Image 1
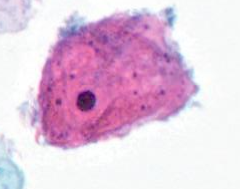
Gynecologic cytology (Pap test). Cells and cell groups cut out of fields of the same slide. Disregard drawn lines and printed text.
Finding: shift in flora suggestive of bacterial vaginosis
Category: organism
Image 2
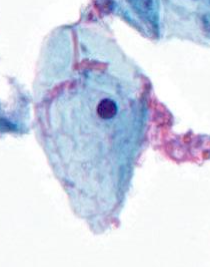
Finding: superficial squamous cell(s)
Category: normal cellular component
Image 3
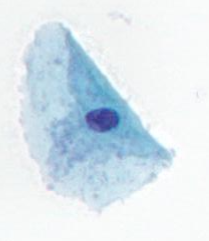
Finding: intermediate squamous cell(s)
Category: normal cellular component
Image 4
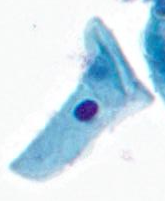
Finding: superficial squamous cell(s)
Category: normal cellular component
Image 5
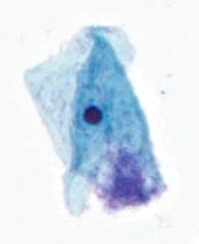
Finding: shift in flora suggestive of bacterial vaginosis
Category: organism
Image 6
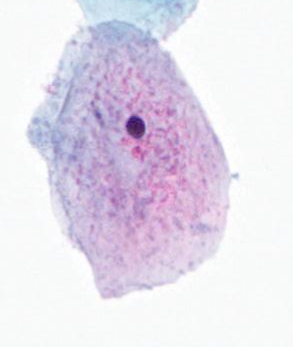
Finding: superficial squamous cell(s)
Category: normal cellular component
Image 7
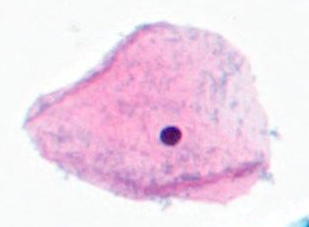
Finding: superficial squamous cell(s)
Category: normal cellular component
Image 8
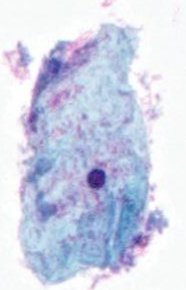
Finding: shift in flora suggestive of bacterial vaginosis
Category: organism